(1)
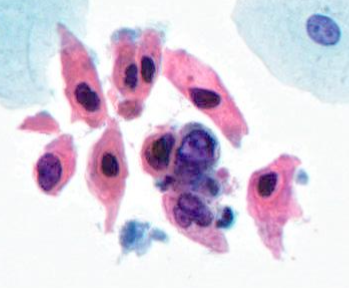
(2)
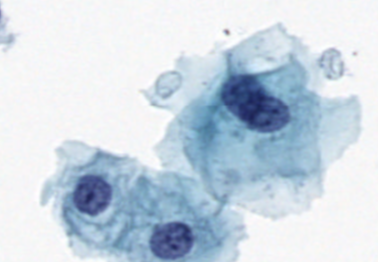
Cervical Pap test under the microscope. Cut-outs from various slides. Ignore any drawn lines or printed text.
Image 1: squamous cell carcinoma
Image 2: intermediate squamous cell(s)